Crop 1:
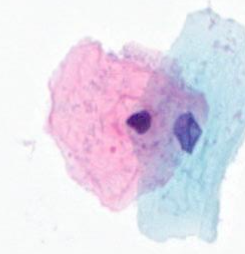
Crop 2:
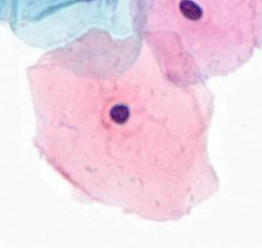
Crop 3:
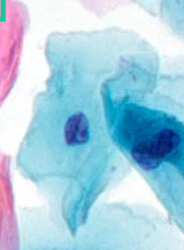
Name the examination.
Pap test, light microscopy.
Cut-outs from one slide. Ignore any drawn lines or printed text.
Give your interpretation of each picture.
Crop 1: superficial squamous cell(s)
Crop 2: superficial squamous cell(s)
Crop 3: intermediate squamous cell(s)